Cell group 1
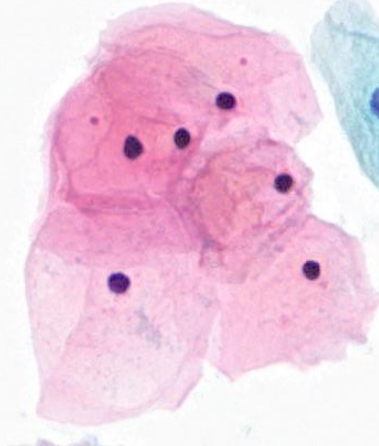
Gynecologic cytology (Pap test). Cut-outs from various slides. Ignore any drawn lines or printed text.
The finding here is superficial squamous cell(s).
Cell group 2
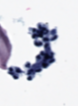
Endocervical glandular cell(s). Category: normal cellular component.
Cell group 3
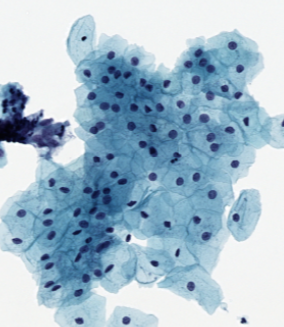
The finding here is intermediate squamous cell(s).
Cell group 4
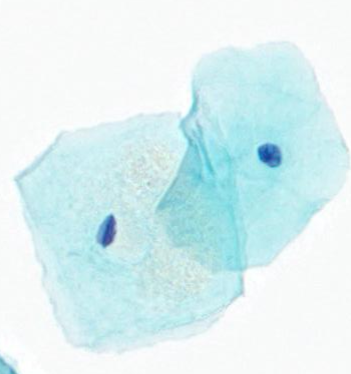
Intermediate squamous cell(s). Category: normal cellular component.